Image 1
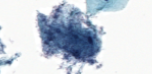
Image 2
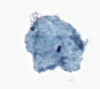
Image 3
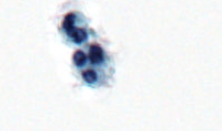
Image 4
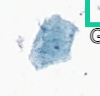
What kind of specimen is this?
Cervical cytology, Papanicolaou stain.
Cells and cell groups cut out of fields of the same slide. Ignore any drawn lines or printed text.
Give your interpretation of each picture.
Image 1: Gardnerella vaginalis (shift in flora suggestive of bacterial vaginosis)
Image 2: Gardnerella vaginalis (shift in flora suggestive of bacterial vaginosis)
Image 3: neutrophil(s)
Image 4: Gardnerella vaginalis (shift in flora suggestive of bacterial vaginosis)